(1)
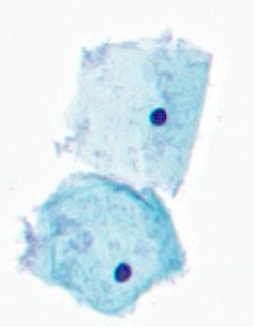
Cervical cytology, Papanicolaou stain.
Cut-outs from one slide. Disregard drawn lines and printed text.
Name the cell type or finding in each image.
Read as intermediate squamous cell(s).
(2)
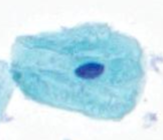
The finding here is intermediate squamous cell(s).
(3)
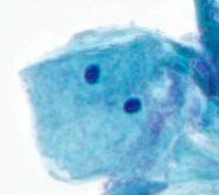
The finding here is Gardnerella vaginalis (shift in flora suggestive of bacterial vaginosis).
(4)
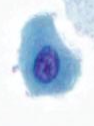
Read as squamous metaplasia.